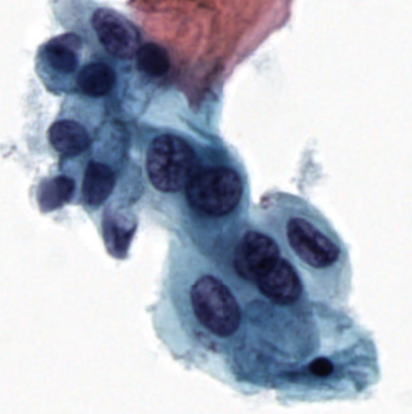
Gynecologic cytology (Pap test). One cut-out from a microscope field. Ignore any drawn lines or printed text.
HSIL.